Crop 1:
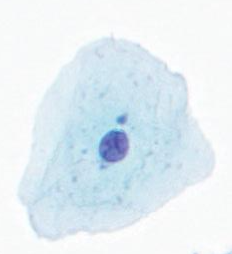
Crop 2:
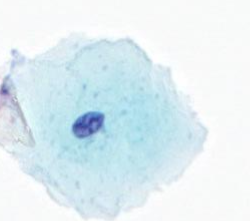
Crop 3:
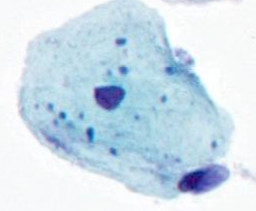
Cervical Pap test under the microscope.
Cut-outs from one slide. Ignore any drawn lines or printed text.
Crop 1: intermediate squamous cell(s)
Crop 2: intermediate squamous cell(s)
Crop 3: intermediate squamous cell(s)